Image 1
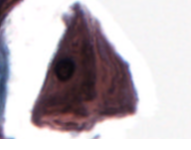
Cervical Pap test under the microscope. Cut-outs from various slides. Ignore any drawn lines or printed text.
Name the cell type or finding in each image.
Superficial squamous cell(s). Category: normal cellular component.
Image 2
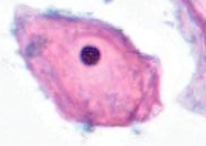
Interpretation: superficial squamous cell(s).
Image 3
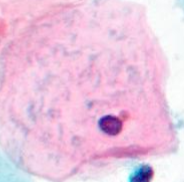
Read as superficial squamous cell(s).
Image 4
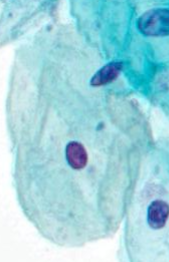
The finding here is superficial squamous cell(s).